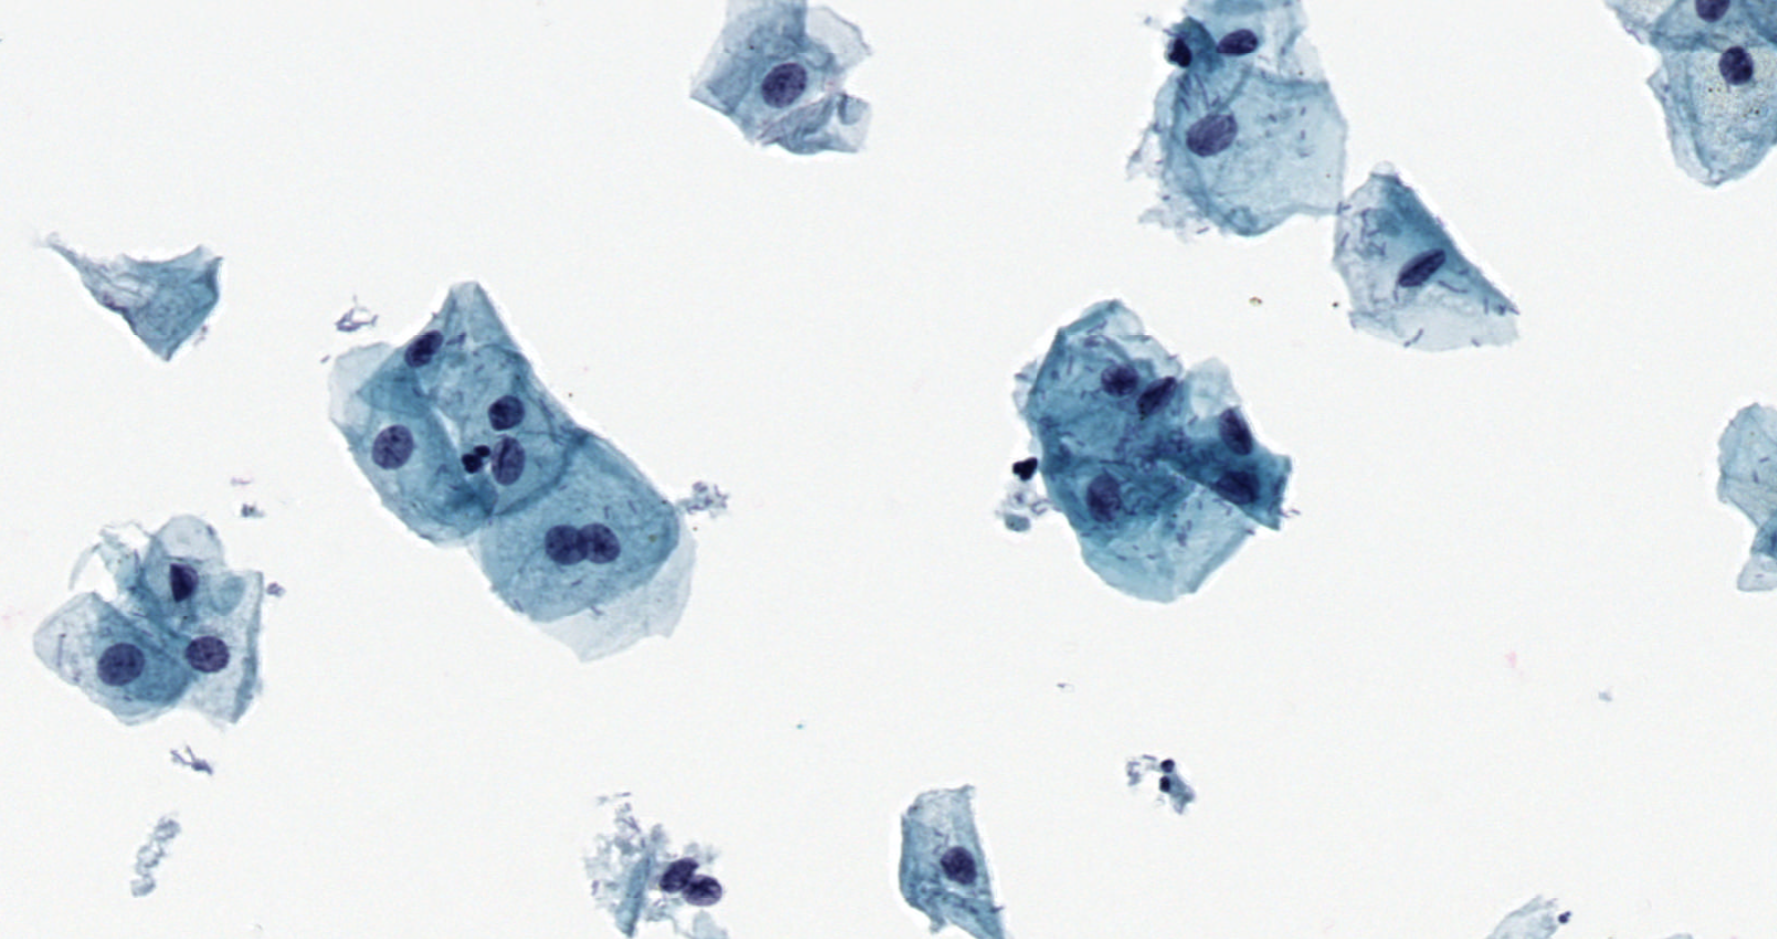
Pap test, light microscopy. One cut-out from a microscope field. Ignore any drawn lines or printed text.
Finding: intermediate squamous cell(s)
Category: normal cellular component